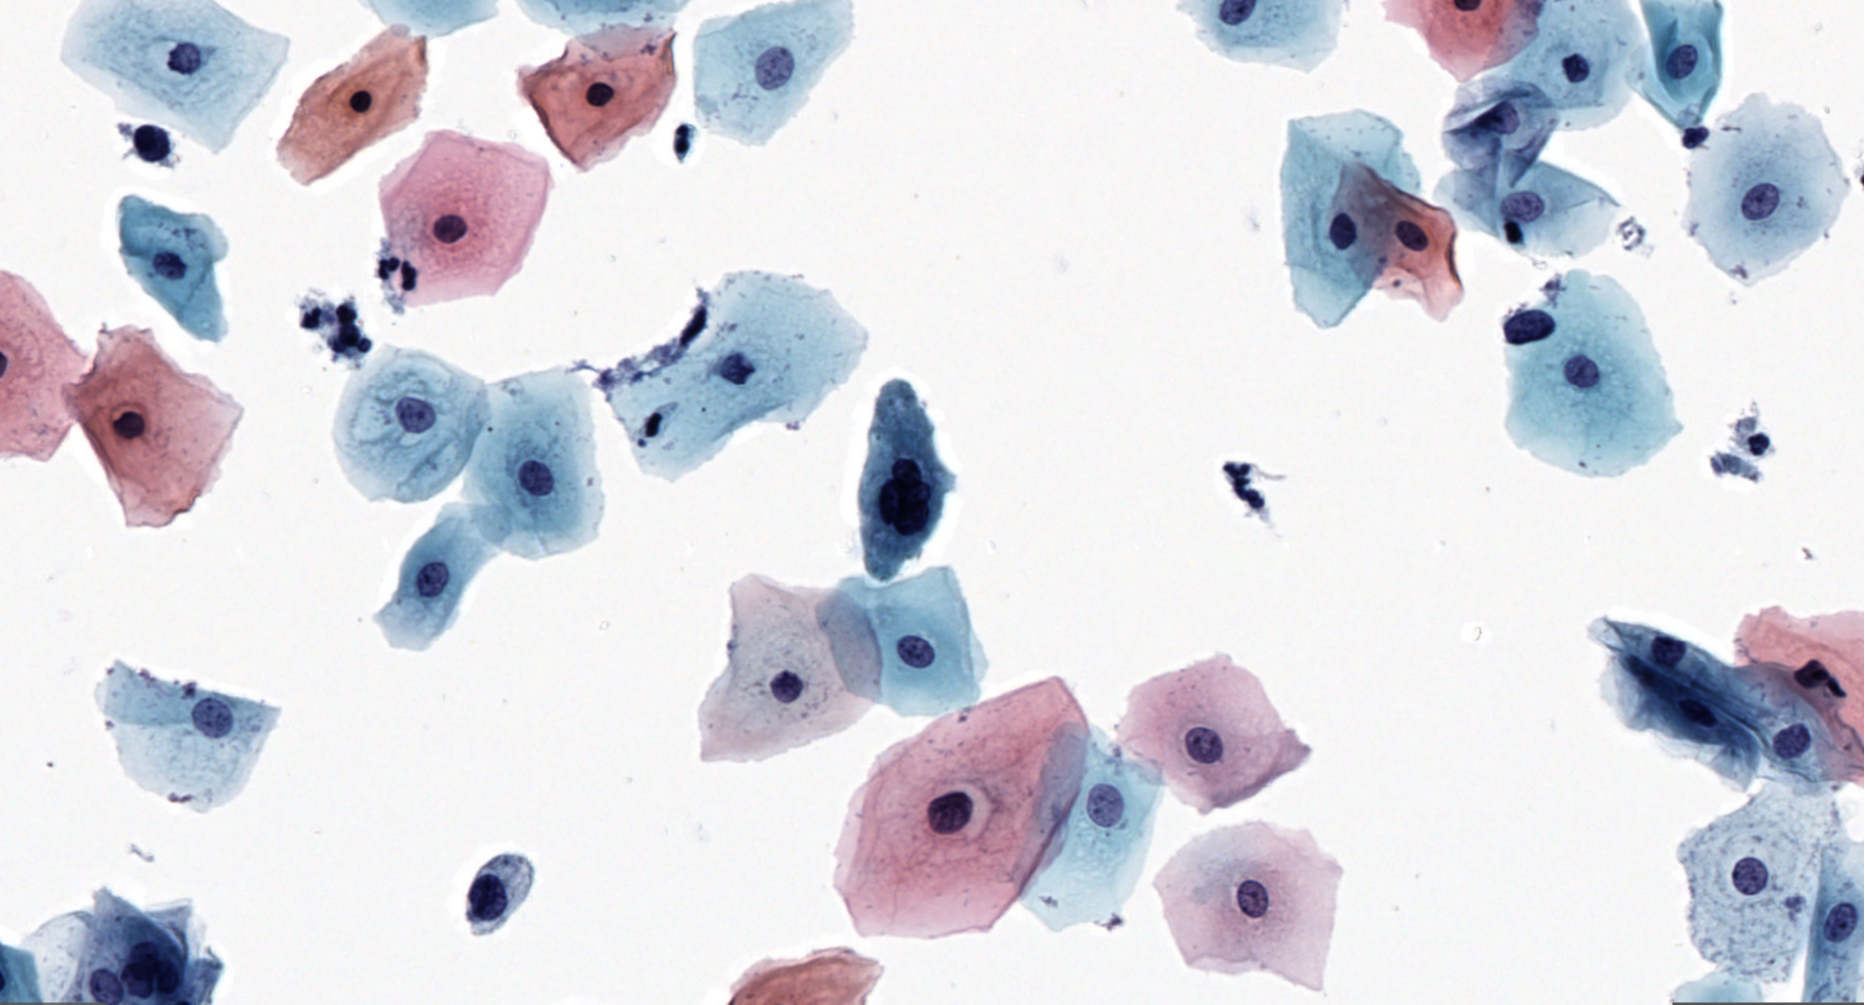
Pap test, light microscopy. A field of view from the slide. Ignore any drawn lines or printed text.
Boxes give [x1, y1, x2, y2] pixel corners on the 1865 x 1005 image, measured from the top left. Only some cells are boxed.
Superficial squamous cell(s) at [48, 285, 271, 573]
Superficial squamous cell(s) at [247, 17, 465, 206]
HSIL at [440, 822, 549, 975]
ASC-US at [510, 22, 709, 173]
Superficial squamous cell(s) at [689, 545, 914, 773]
HSIL at [832, 342, 969, 612]
LSIL at [1230, 86, 1513, 336]